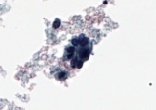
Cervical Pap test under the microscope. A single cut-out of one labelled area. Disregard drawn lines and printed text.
Seen here: HSIL (category: epithelial cell abnormality, squamous).